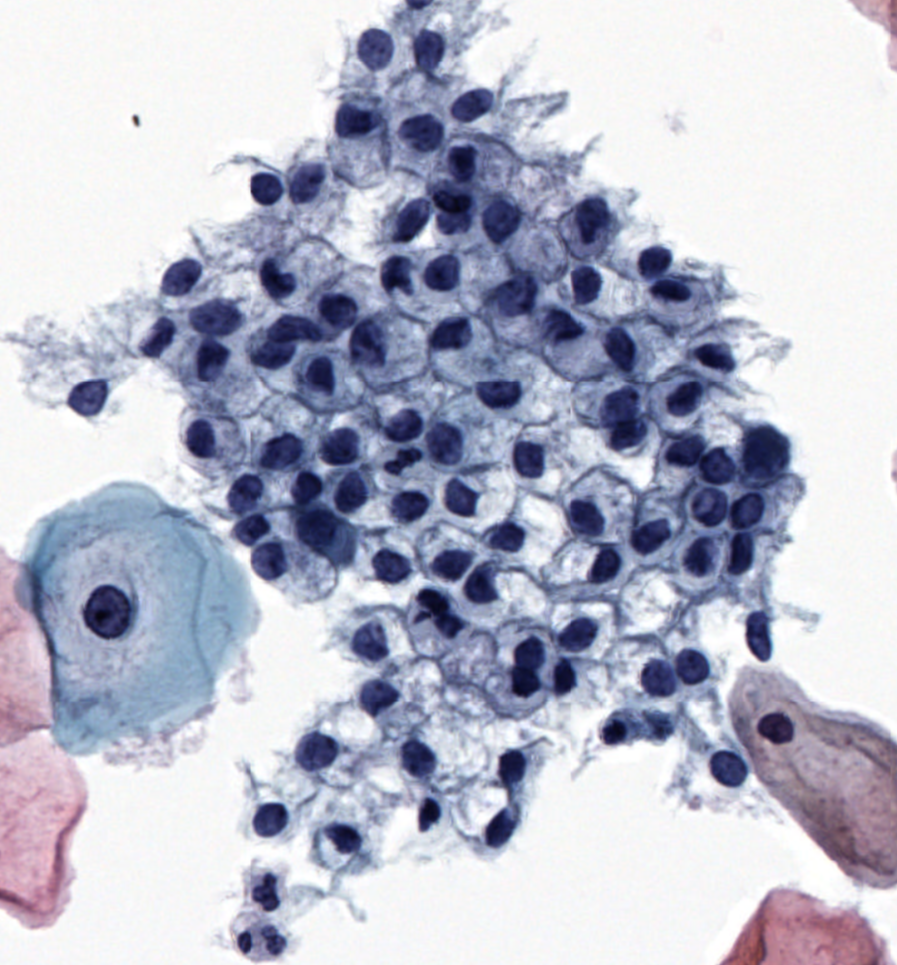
Gynecologic cytology (Pap test).
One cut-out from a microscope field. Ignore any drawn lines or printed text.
Finding: endocervical cell(s)
Category: normal cellular component